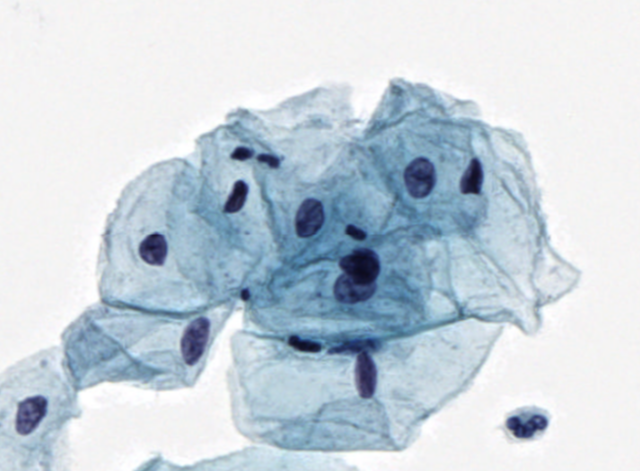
Pap test, light microscopy.
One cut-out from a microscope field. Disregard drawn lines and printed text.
Intermediate squamous cell(s).